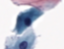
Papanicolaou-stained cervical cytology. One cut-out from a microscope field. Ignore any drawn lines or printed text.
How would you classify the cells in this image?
Interpretation: squamous metaplasia.